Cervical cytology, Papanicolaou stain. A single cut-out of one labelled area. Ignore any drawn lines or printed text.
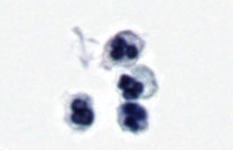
{"finding": "neutrophil(s)"}